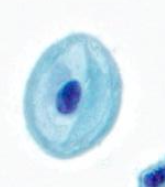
Gynecologic cytology (Pap test).
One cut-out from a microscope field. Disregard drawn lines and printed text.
Read as intermediate squamous cell(s).